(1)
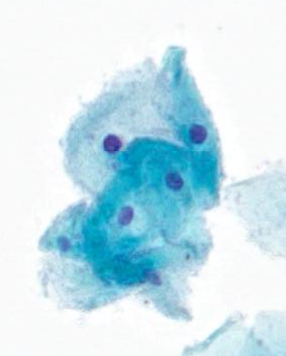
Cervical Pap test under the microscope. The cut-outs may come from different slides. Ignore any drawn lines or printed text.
Squamous cell(s) with a perinuclear halo.
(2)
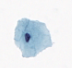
Read as intermediate squamous cell(s).
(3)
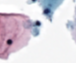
Read as Trichomonas vaginalis.
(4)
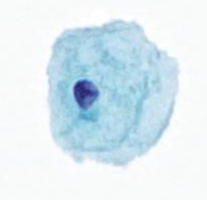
Seen here: intermediate squamous cell(s) (category: normal cellular component).